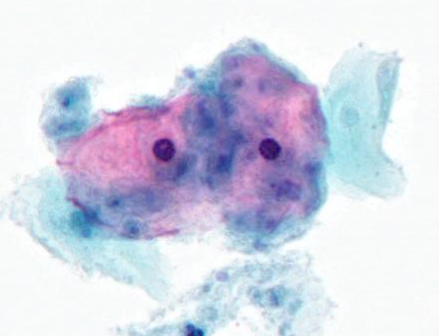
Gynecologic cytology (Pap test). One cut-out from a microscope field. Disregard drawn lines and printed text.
The finding here is Trichomonas vaginalis.